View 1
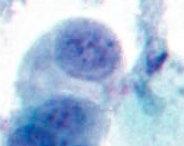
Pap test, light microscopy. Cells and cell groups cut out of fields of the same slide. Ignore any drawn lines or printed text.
Low-grade squamous intraepithelial lesion (LSIL).
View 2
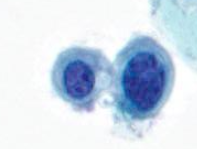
High-grade squamous intraepithelial lesion (HSIL).
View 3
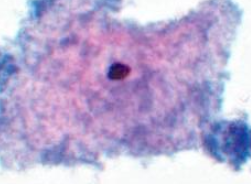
Gardnerella vaginalis.
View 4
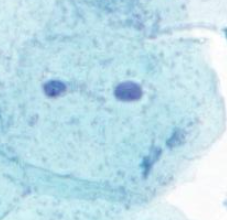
Read as Gardnerella vaginalis.
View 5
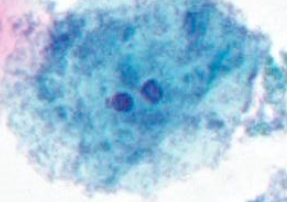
Interpretation: Gardnerella vaginalis.
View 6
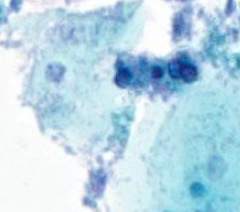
The finding here is Gardnerella vaginalis.